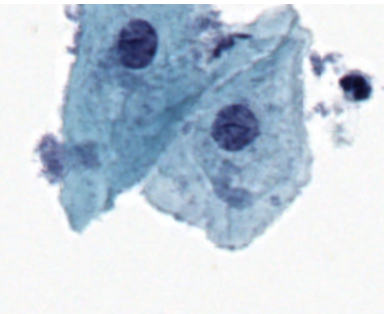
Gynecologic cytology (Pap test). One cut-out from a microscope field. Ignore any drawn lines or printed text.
{"finding": "intermediate squamous cell(s)", "category": "normal cellular component"}